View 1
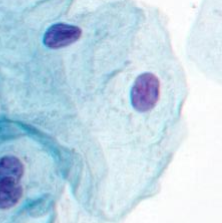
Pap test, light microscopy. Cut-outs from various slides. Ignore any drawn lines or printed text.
Read as intermediate squamous cell(s).
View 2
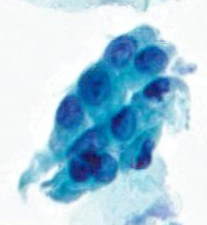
The finding here is endocervical glandular cell(s).
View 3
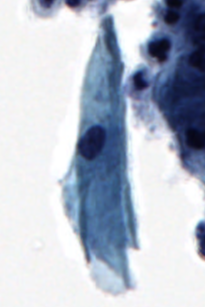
This shows superficial squamous cell(s).
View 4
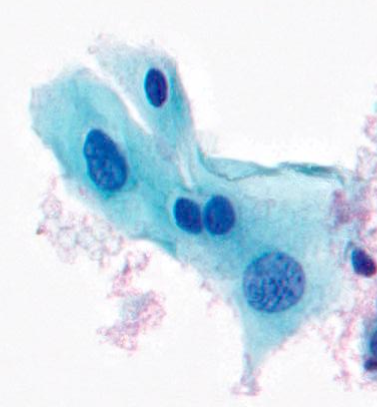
Seen here: LSIL (category: epithelial cell abnormality, squamous).